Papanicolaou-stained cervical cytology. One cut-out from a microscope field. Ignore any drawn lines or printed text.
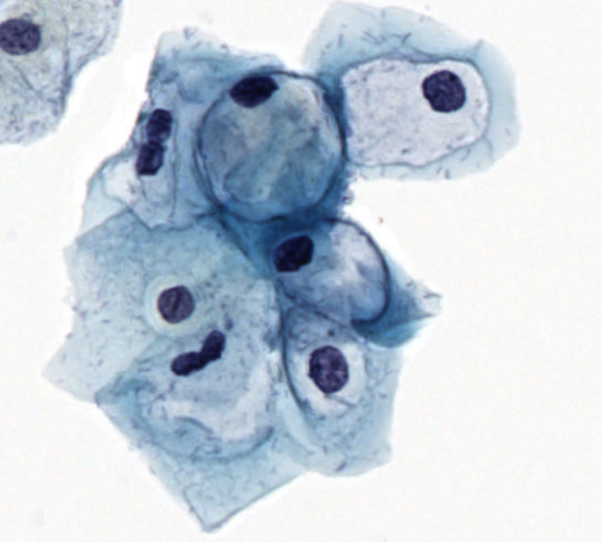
This shows LSIL.